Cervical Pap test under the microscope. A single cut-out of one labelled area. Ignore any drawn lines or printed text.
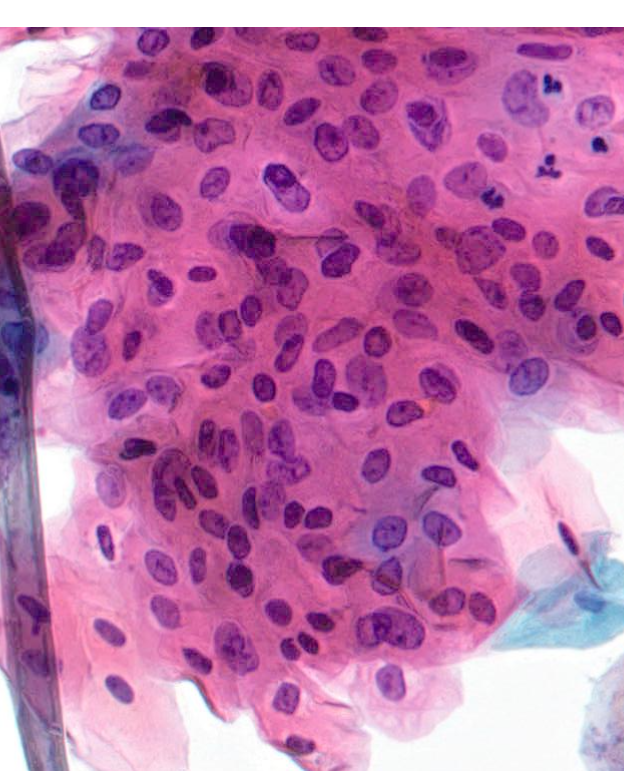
The finding here is ASC-US.